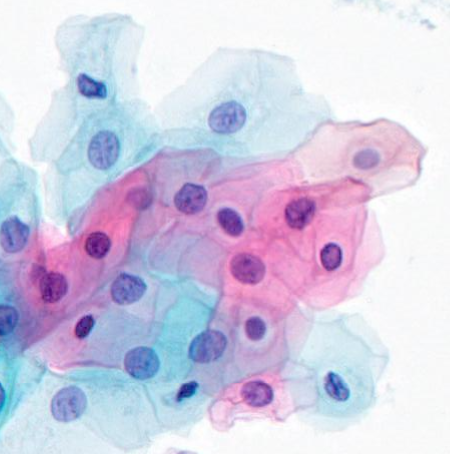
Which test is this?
Cervical cytology, Papanicolaou stain.
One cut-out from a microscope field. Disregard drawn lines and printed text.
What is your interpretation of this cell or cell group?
The finding here is intermediate squamous cell(s).